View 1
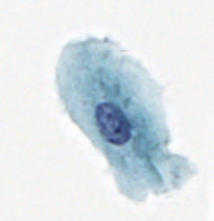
Gynecologic cytology (Pap test).
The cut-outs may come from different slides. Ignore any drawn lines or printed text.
{"finding": "intermediate squamous cell(s)", "category": "normal cellular component"}
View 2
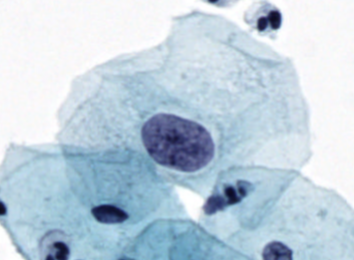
{"finding": "LSIL", "category": "epithelial cell abnormality, squamous"}
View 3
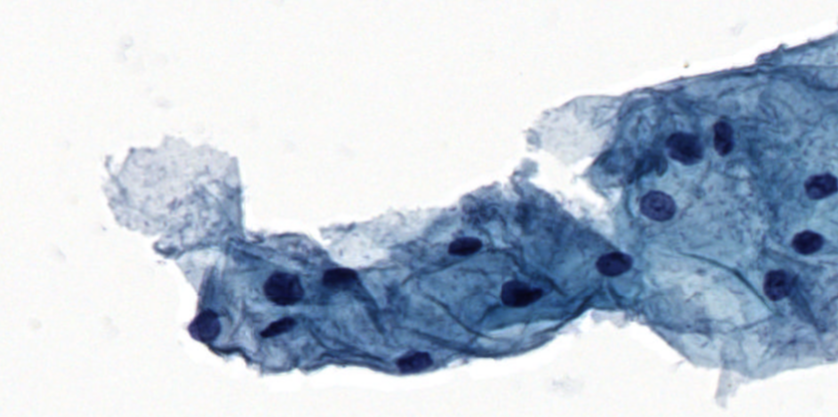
{"finding": "Gardnerella vaginalis", "category": "organism"}
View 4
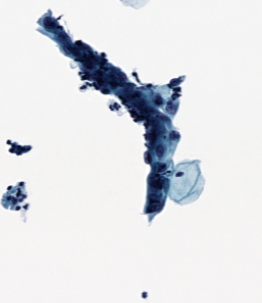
{"finding": "squamous cell(s) with repair", "category": "non-neoplastic finding"}
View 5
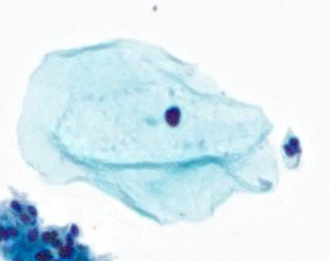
{"finding": "superficial squamous cell(s)", "category": "normal cellular component"}
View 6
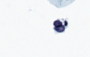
{"finding": "HSIL", "category": "epithelial cell abnormality, squamous"}
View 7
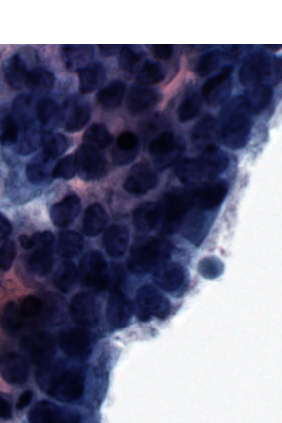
{"finding": "endocervical cell(s)", "category": "normal cellular component"}
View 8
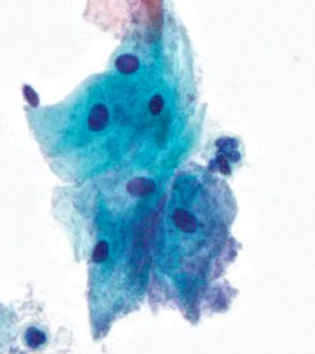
{"finding": "Gardnerella vaginalis", "category": "organism"}